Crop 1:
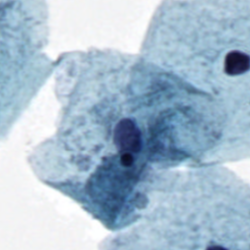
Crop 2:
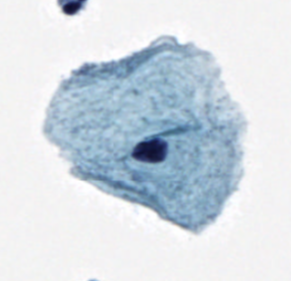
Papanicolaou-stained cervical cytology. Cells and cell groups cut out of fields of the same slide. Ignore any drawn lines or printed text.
Crop 1: intermediate squamous cell(s)
Crop 2: intermediate squamous cell(s)